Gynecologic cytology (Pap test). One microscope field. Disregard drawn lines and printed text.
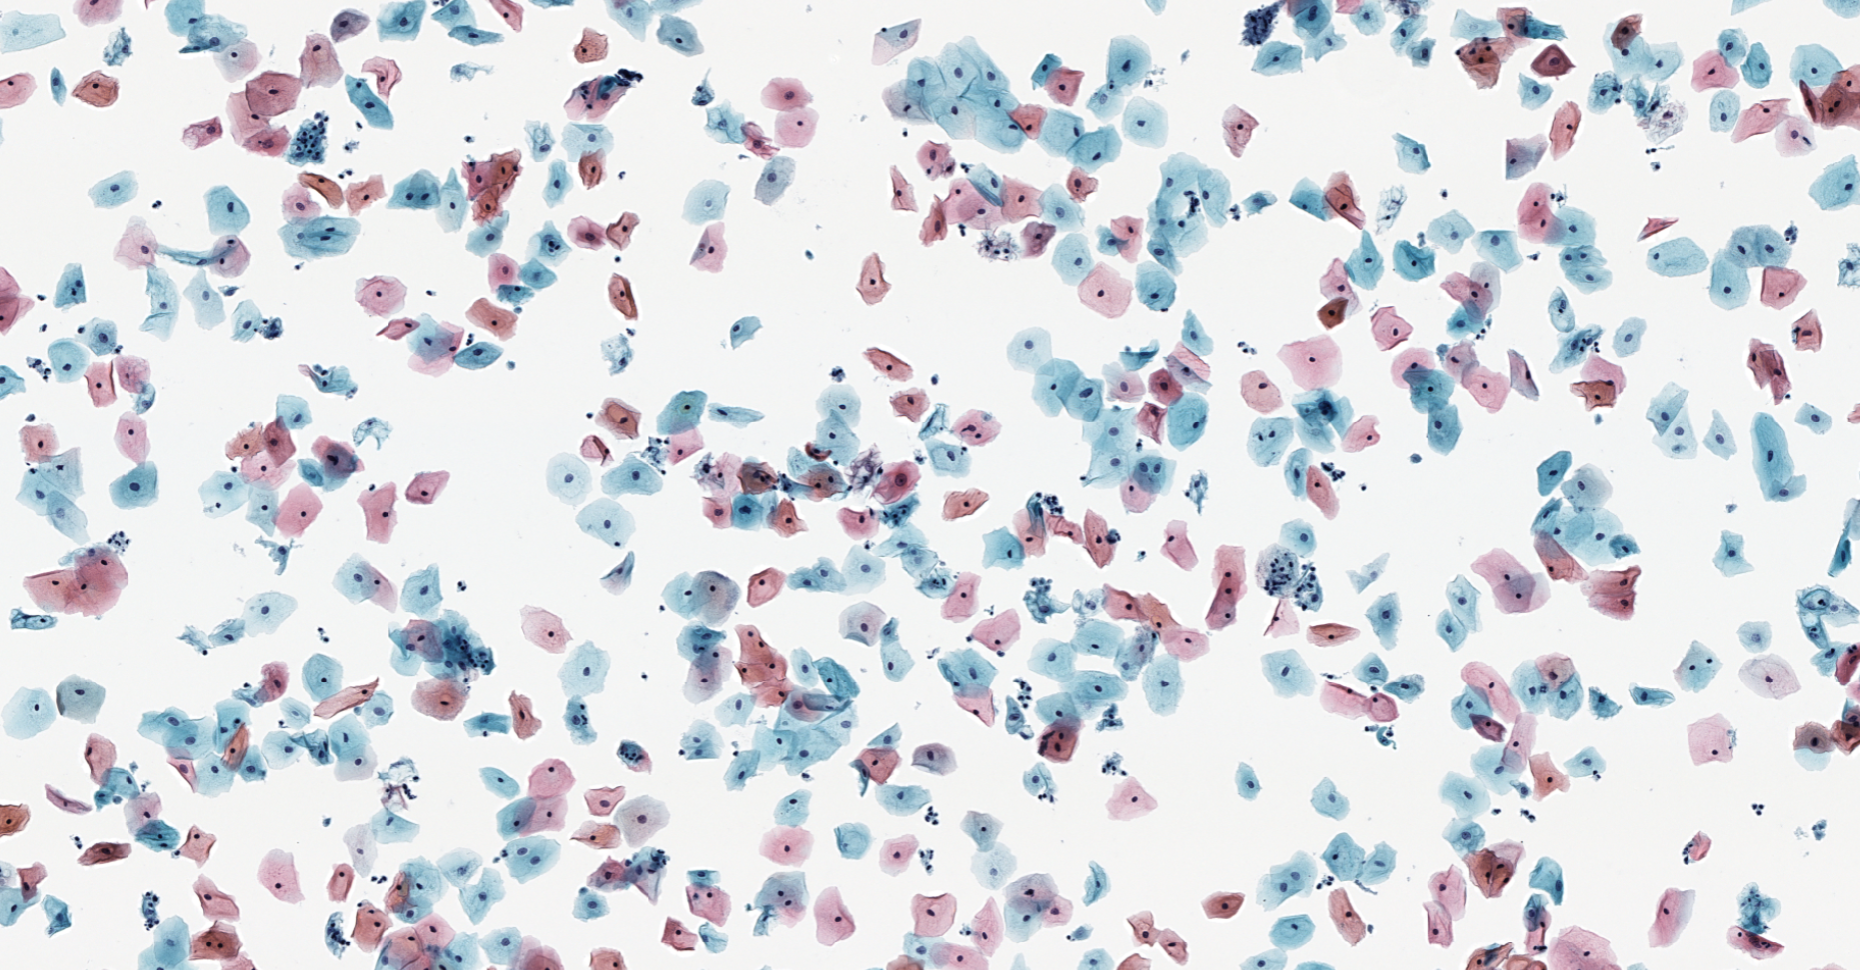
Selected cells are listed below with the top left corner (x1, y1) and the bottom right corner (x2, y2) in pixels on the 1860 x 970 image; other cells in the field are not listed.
1. Squamous cell(s) with repair: x1=844, y1=423, x2=961, y2=543